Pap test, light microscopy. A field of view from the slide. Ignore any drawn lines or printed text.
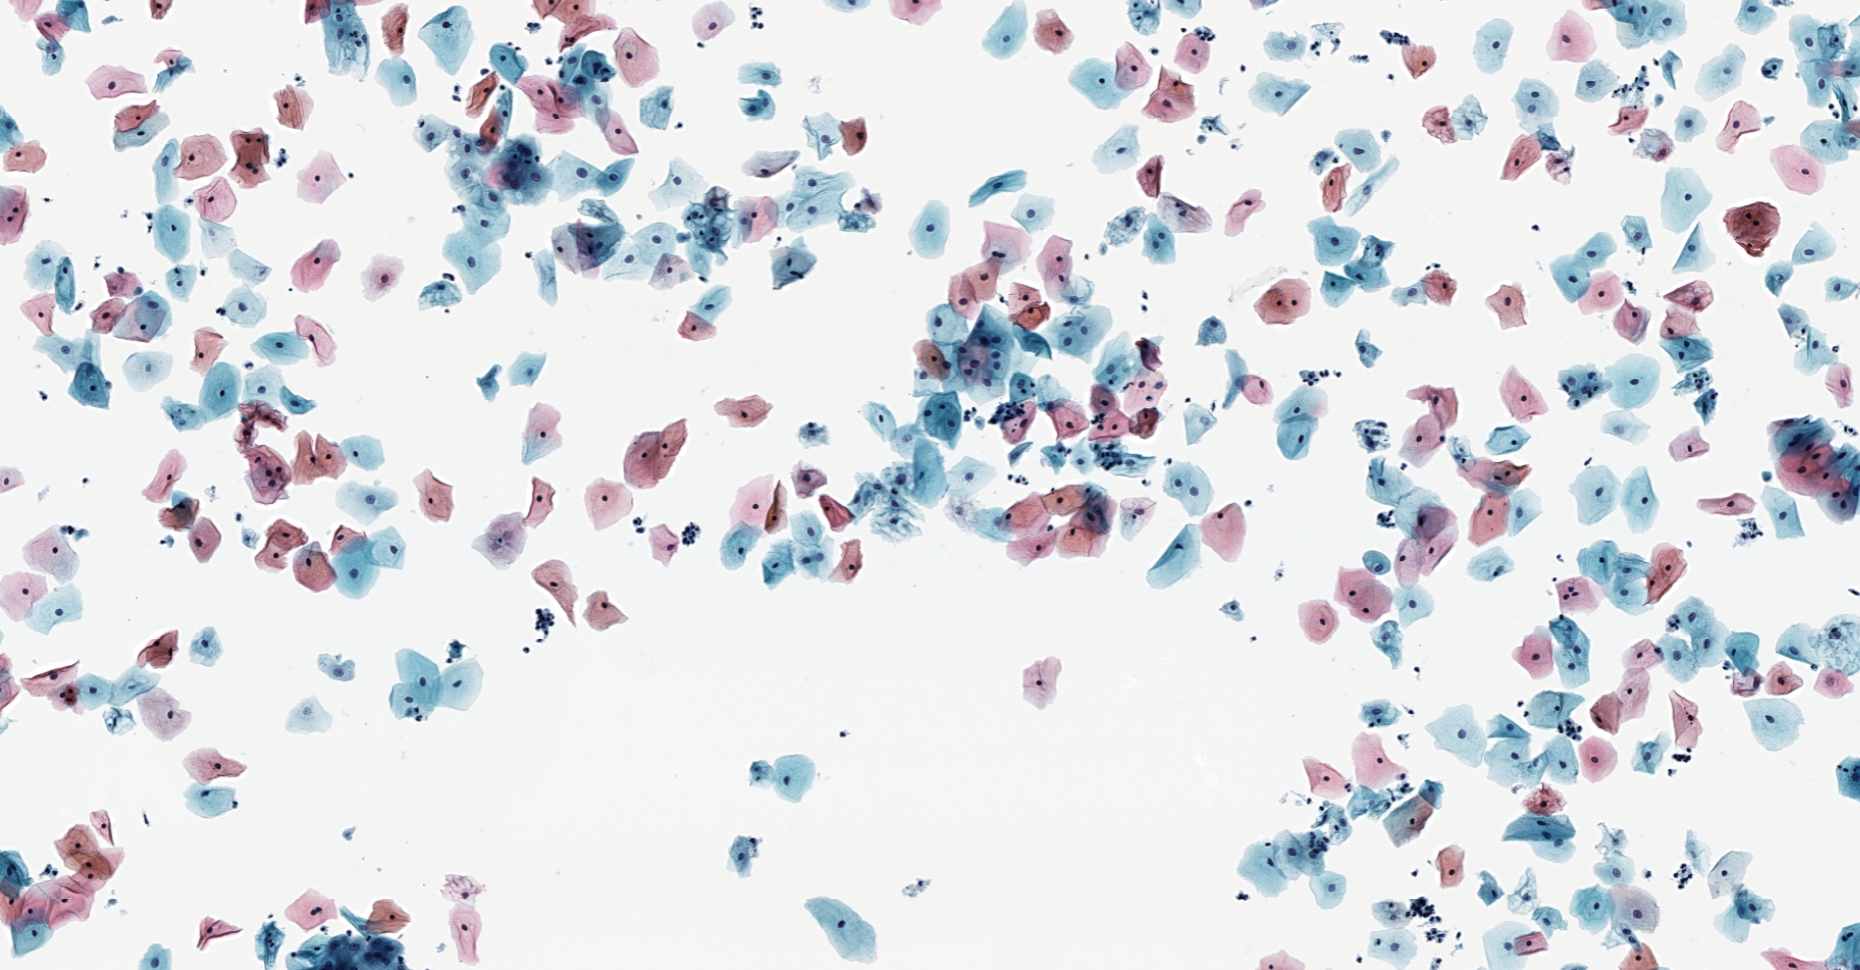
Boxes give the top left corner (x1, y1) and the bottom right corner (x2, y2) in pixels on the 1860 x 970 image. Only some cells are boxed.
- x1=796, y1=373, x2=1054, y2=608: intermediate squamous cell(s)